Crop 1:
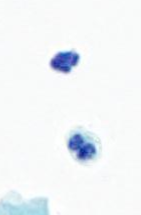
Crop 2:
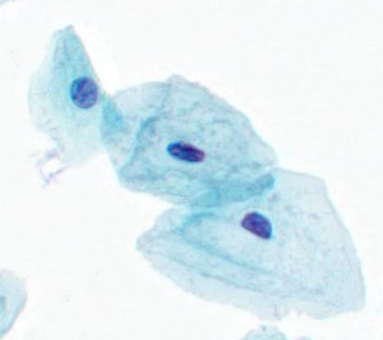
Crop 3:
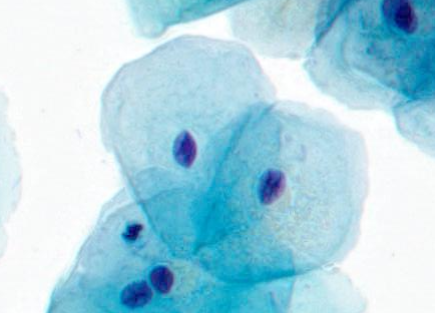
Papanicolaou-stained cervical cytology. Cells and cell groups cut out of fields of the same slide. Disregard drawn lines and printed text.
{"crop_1": "neutrophil(s)", "crop_2": "intermediate squamous cell(s)", "crop_3": "intermediate squamous cell(s)"}